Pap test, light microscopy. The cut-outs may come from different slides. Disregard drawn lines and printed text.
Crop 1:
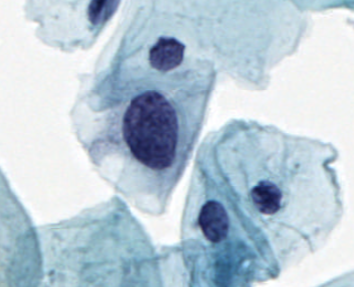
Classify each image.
Read as atypical squamous cells, cannot exclude HSIL (ASC-H).
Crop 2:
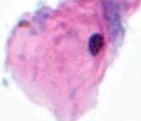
Superficial squamous cell(s).
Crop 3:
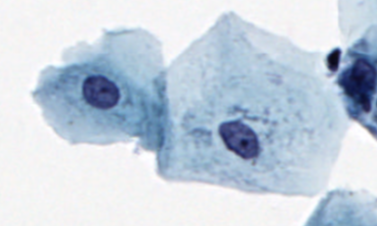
Interpretation: intermediate squamous cell(s).
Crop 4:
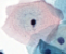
Superficial squamous cell(s).
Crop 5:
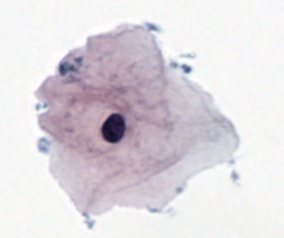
Read as superficial squamous cell(s).
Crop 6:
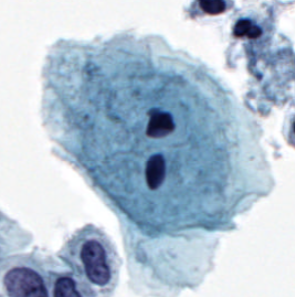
Read as superficial squamous cell(s).
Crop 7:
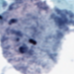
Shift in flora suggestive of bacterial vaginosis.
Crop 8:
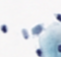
Seen here: Trichomonas vaginalis (category: organism).